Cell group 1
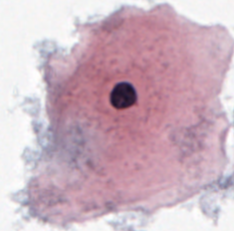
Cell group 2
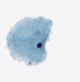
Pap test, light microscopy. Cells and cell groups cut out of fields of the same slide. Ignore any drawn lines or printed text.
Cell group 1: superficial squamous cell(s)
Cell group 2: superficial squamous cell(s)